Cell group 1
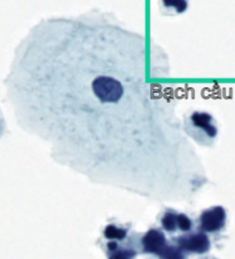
Pap test, light microscopy.
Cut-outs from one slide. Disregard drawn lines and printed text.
Finding: intermediate squamous cell(s)
Category: normal cellular component
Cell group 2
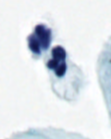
Finding: neutrophil(s)
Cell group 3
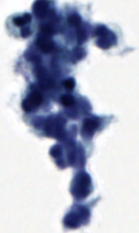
Finding: neutrophil(s)
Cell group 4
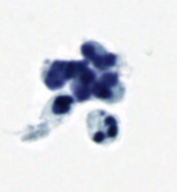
Finding: neutrophil(s)
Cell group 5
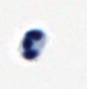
Finding: neutrophil(s)